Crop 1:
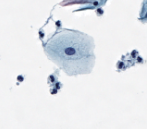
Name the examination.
Cervical cytology, Papanicolaou stain.
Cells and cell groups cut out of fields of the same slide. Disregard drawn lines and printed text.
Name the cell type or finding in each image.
Intermediate squamous cell(s). Category: normal cellular component.
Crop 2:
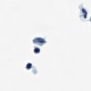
The finding here is Trichomonas vaginalis.
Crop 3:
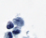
Read as Trichomonas vaginalis.
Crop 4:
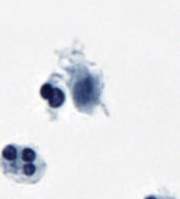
Read as Trichomonas vaginalis.
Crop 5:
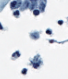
Seen here: Trichomonas vaginalis (category: organism).
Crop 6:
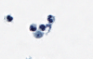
This shows Trichomonas vaginalis.
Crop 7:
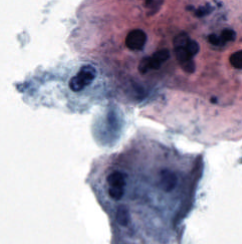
The finding here is Trichomonas vaginalis.
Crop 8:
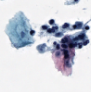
Interpretation: Trichomonas vaginalis.